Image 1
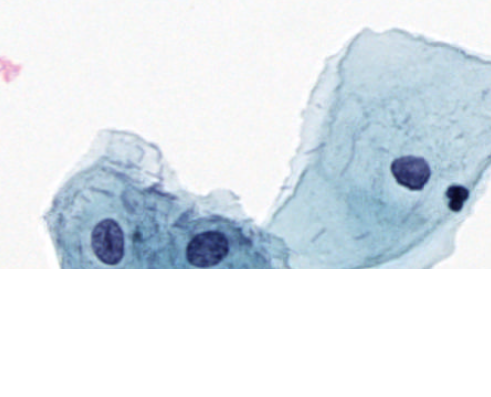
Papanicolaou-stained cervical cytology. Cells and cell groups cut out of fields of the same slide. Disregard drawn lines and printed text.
{"finding": "intermediate squamous cell(s)", "category": "normal cellular component"}
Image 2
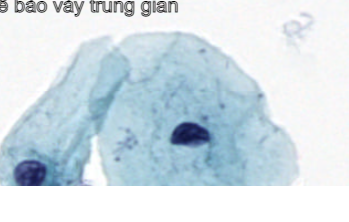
{"finding": "intermediate squamous cell(s)", "category": "normal cellular component"}
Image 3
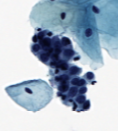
{"finding": "squamous metaplasia", "category": "non-neoplastic finding"}
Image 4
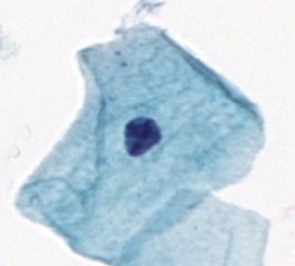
{"finding": "intermediate squamous cell(s)", "category": "normal cellular component"}